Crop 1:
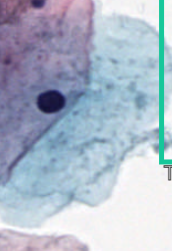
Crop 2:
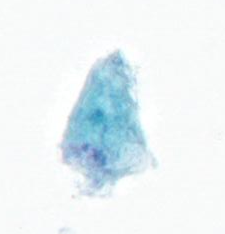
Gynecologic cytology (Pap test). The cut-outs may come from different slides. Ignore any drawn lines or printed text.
{"crop_1": "superficial squamous cell(s)", "crop_2": "Trichomonas vaginalis"}